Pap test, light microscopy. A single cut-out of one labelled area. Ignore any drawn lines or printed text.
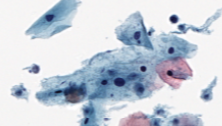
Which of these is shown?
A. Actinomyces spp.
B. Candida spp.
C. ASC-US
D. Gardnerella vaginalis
D. Gardnerella vaginalis